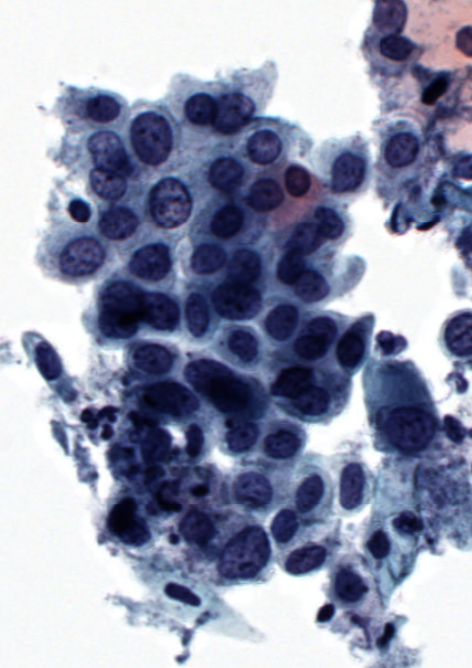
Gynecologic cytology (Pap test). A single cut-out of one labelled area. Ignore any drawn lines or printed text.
The finding here is HSIL.